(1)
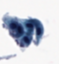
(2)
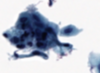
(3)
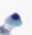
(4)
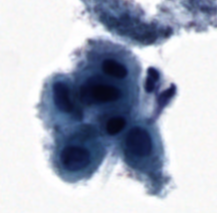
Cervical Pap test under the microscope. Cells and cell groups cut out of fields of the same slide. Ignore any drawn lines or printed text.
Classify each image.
Image 1: squamous metaplasia
Image 2: squamous metaplasia
Image 3: squamous metaplasia
Image 4: squamous metaplasia